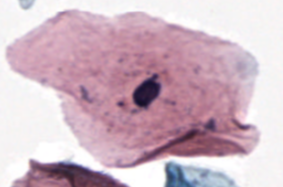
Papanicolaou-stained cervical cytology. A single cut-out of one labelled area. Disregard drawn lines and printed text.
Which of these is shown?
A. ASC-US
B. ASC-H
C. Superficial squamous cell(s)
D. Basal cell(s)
C. Superficial squamous cell(s)